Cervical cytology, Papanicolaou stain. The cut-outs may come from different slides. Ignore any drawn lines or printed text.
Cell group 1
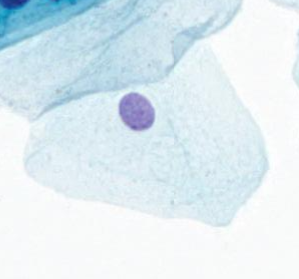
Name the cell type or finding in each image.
Intermediate squamous cell(s).
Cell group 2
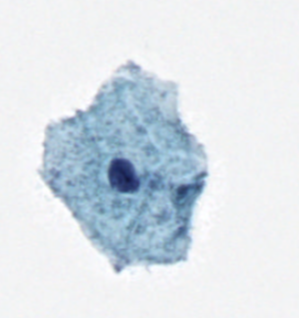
Read as intermediate squamous cell(s).
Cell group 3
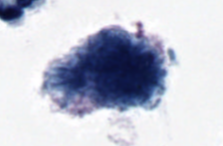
Seen here: bacteria morphologically consistent with Actinomyces spp. (category: organism).
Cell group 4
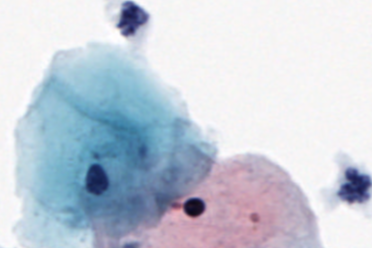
Interpretation: superficial squamous cell(s).